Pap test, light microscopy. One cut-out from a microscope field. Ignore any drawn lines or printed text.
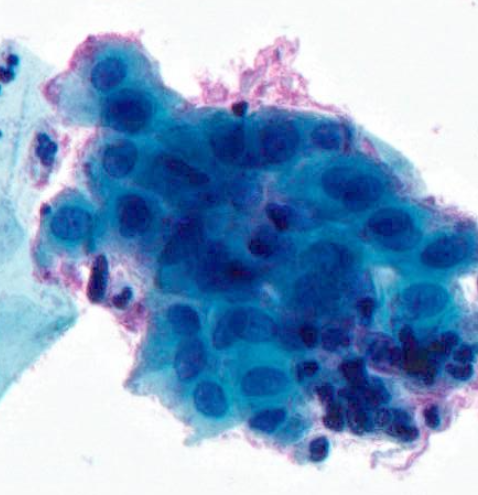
Seen here: squamous metaplasia (category: non-neoplastic finding).